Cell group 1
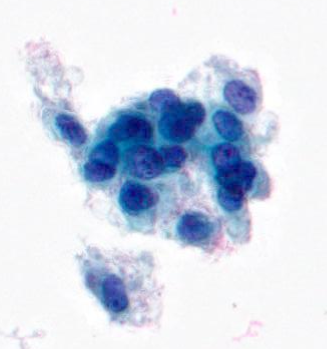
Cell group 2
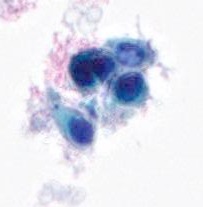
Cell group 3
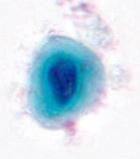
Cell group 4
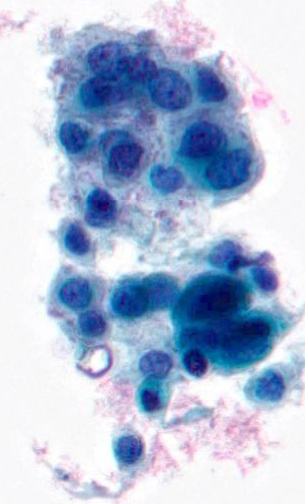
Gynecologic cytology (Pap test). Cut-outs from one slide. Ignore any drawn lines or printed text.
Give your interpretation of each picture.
Cell group 1: high-grade squamous intraepithelial lesion (HSIL)
Cell group 2: high-grade squamous intraepithelial lesion (HSIL)
Cell group 3: LSIL
Cell group 4: high-grade squamous intraepithelial lesion (HSIL)